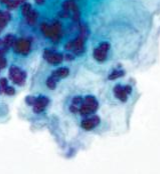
Pap test, light microscopy.
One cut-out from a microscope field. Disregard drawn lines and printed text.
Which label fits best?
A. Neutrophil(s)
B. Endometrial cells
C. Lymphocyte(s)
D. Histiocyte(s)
A. Neutrophil(s)